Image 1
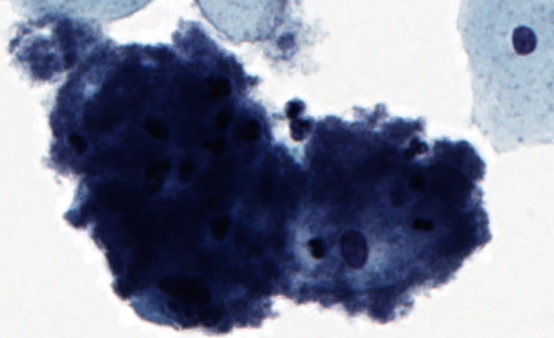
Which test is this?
Cervical cytology, Papanicolaou stain.
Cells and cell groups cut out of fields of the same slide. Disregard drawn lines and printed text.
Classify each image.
Seen here: shift in flora suggestive of bacterial vaginosis (category: organism).
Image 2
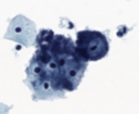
Read as shift in flora suggestive of bacterial vaginosis.
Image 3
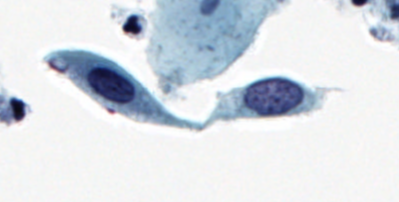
Interpretation: atypical squamous cells, cannot exclude HSIL (ASC-H).